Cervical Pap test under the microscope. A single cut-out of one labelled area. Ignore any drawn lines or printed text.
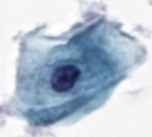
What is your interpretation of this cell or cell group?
This shows intermediate squamous cell(s).